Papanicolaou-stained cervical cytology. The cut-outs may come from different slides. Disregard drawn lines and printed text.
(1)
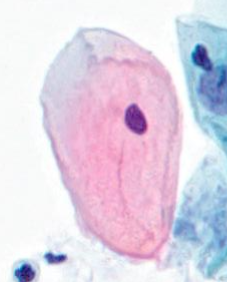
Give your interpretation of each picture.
Read as superficial squamous cell(s).
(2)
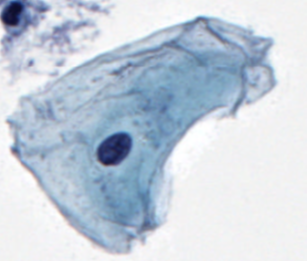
Read as superficial squamous cell(s).
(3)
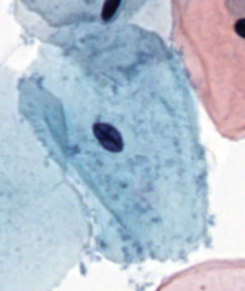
Seen here: superficial squamous cell(s) (category: normal cellular component).
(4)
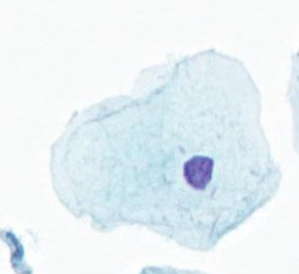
Seen here: intermediate squamous cell(s) (category: normal cellular component).
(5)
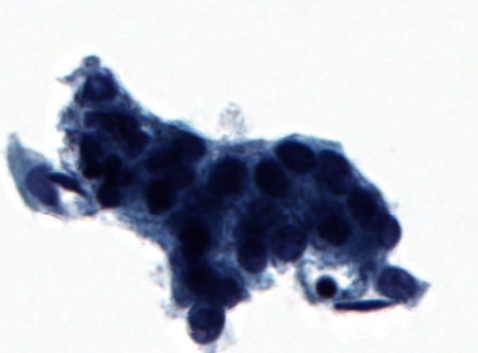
Interpretation: endometrial cells.
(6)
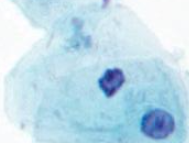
The finding here is superficial squamous cell(s).